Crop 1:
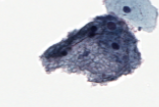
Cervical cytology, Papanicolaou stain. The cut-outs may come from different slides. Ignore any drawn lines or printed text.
Gardnerella vaginalis (shift in flora suggestive of bacterial vaginosis). Category: organism.
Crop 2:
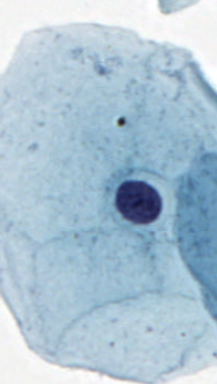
Seen here: intermediate squamous cell(s) (category: normal cellular component).
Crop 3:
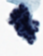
This shows neutrophil(s).
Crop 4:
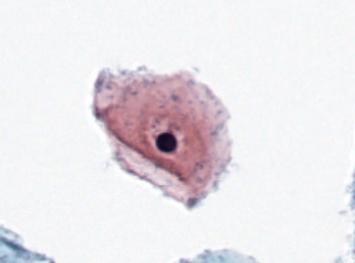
Seen here: superficial squamous cell(s) (category: normal cellular component).
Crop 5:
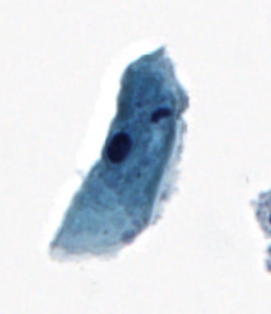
This shows superficial squamous cell(s).
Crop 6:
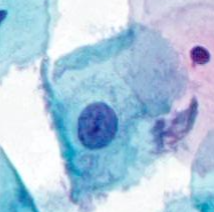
The finding here is intermediate squamous cell(s).
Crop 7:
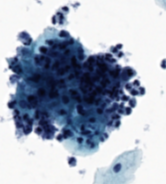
Read as neutrophil(s).
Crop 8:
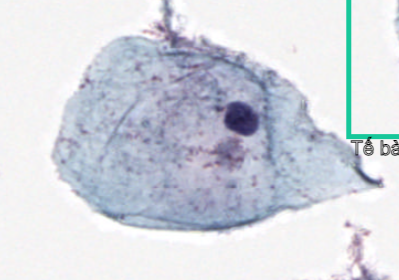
Intermediate squamous cell(s). Category: normal cellular component.